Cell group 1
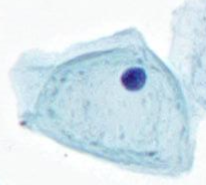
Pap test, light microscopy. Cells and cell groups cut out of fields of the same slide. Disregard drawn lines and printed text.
Intermediate squamous cell(s).
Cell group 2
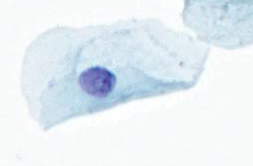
Read as intermediate squamous cell(s).
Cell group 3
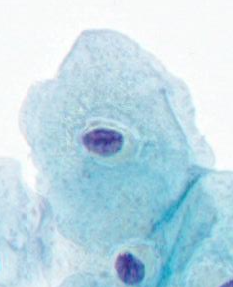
The finding here is intermediate squamous cell(s).
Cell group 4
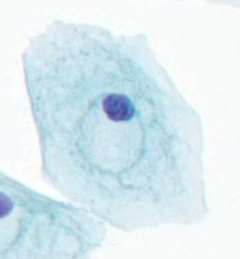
Intermediate squamous cell(s).
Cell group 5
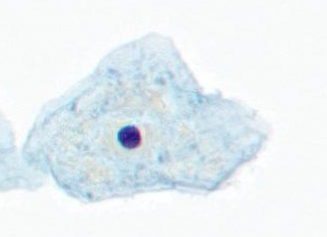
Interpretation: superficial squamous cell(s).